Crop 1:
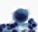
Cervical Pap test under the microscope.
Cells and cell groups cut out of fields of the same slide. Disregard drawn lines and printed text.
Finding: ASC-H
Category: epithelial cell abnormality, squamous
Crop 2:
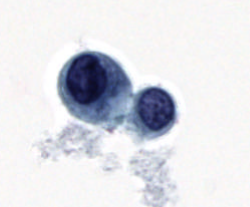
Finding: HSIL
Category: epithelial cell abnormality, squamous